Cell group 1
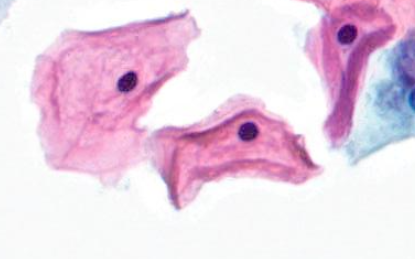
Pap test, light microscopy.
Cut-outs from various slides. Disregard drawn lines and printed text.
Finding: superficial squamous cell(s)
Category: normal cellular component
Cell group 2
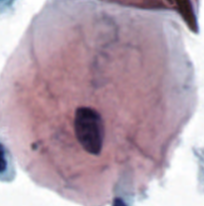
Finding: superficial squamous cell(s)
Category: normal cellular component
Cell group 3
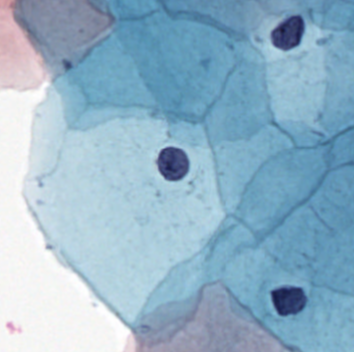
Finding: intermediate squamous cell(s)
Category: normal cellular component
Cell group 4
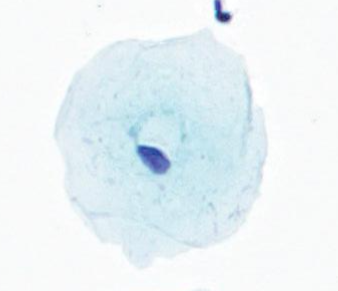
Finding: intermediate squamous cell(s)
Category: normal cellular component
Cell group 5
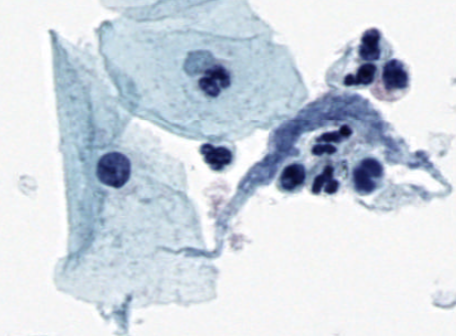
Finding: intermediate squamous cell(s)
Category: normal cellular component
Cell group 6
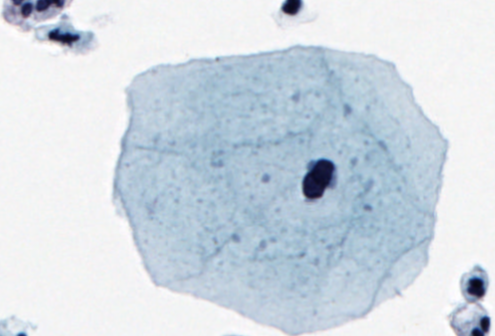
Finding: superficial squamous cell(s)
Category: normal cellular component